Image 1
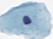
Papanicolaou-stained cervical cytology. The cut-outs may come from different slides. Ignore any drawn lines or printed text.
Seen here: intermediate squamous cell(s) (category: normal cellular component).
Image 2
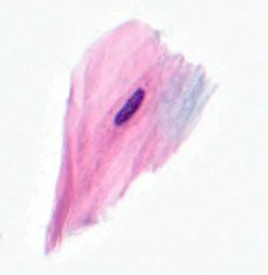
Superficial squamous cell(s).
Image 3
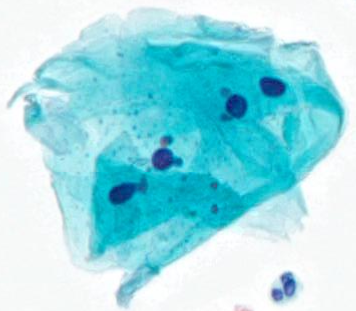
This shows superficial squamous cell(s).
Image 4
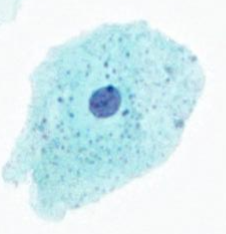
Intermediate squamous cell(s).
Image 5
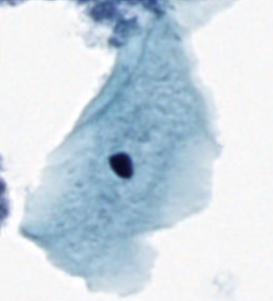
The finding here is superficial squamous cell(s).
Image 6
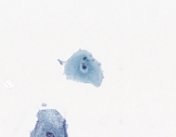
The finding here is squamous cell(s) with a perinuclear halo.